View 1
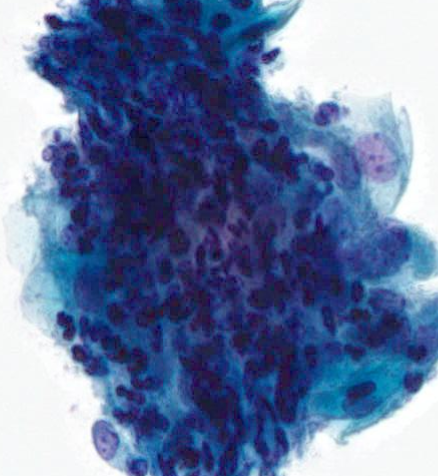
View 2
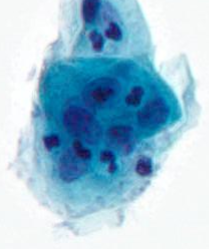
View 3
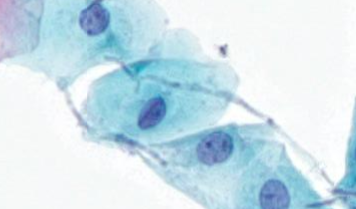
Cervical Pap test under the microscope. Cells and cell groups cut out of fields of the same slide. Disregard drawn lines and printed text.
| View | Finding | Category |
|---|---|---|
| 1 | neutrophil(s) | - |
| 2 | squamous metaplasia | non-neoplastic finding |
| 3 | fungal organisms morphologically consistent with Candida spp. | organism |